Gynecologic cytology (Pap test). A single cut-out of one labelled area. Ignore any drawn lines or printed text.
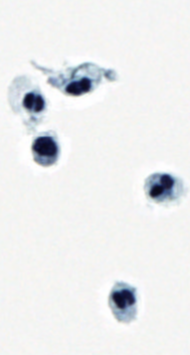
This shows neutrophil(s).